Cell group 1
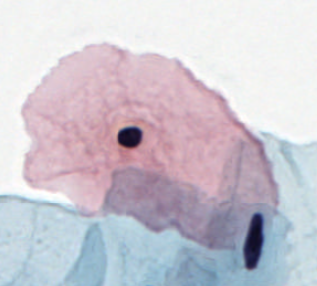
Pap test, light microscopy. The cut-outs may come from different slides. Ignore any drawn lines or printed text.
The finding here is superficial squamous cell(s).
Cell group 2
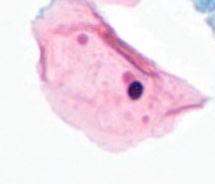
Interpretation: superficial squamous cell(s).
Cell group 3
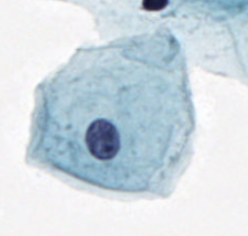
Interpretation: intermediate squamous cell(s).
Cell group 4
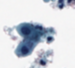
Squamous metaplasia. Category: non-neoplastic finding.